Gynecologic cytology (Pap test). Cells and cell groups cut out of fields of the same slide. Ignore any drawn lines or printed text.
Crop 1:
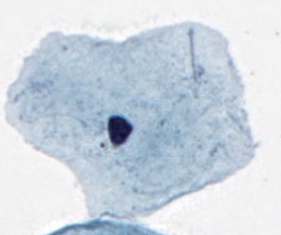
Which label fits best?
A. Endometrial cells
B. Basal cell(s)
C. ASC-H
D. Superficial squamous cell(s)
D. Superficial squamous cell(s)
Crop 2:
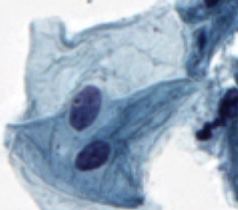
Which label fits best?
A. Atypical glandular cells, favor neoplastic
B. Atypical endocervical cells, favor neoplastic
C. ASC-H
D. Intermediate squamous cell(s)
D. Intermediate squamous cell(s)